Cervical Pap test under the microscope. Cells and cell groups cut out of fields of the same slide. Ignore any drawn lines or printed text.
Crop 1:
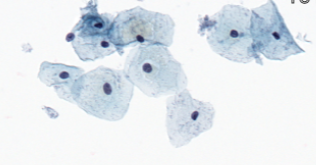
Seen here: intermediate squamous cell(s) (category: normal cellular component).
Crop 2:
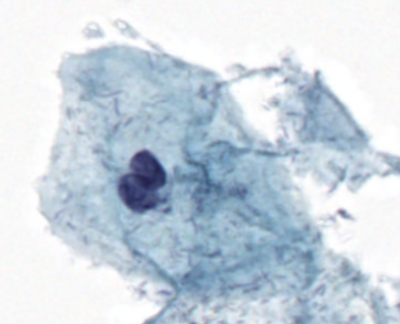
This shows intermediate squamous cell(s).
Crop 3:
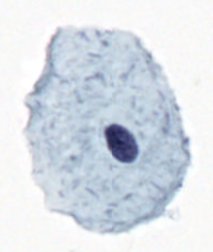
Interpretation: intermediate squamous cell(s).